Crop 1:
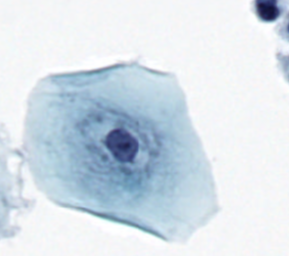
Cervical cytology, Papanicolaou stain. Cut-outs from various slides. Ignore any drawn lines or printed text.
Seen here: intermediate squamous cell(s) (category: normal cellular component).
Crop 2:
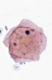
Seen here: superficial squamous cell(s) (category: normal cellular component).
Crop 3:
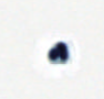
Read as polymorphonuclear neutrophil(s).
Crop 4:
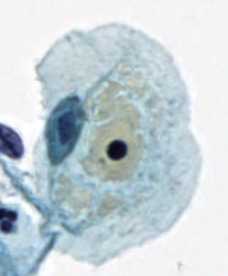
This shows intermediate squamous cell(s).
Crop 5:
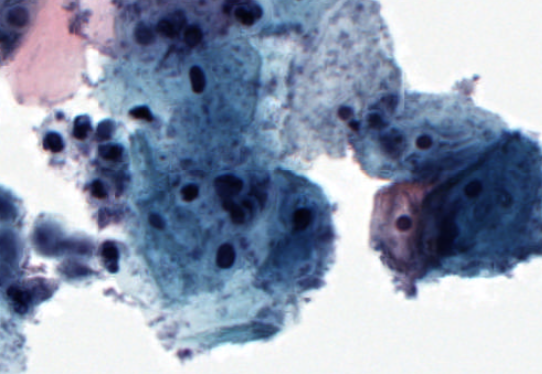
Gardnerella vaginalis.
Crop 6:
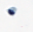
The finding here is polymorphonuclear neutrophil(s).